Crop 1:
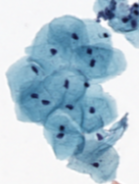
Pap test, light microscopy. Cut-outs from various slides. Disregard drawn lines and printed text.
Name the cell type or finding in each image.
Superficial squamous cell(s).
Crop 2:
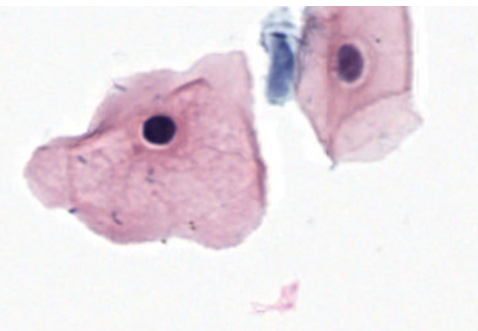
Interpretation: superficial squamous cell(s).
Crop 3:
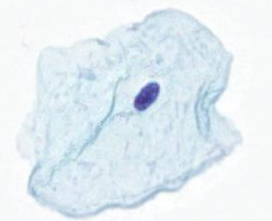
Read as superficial squamous cell(s).
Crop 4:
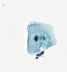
Seen here: intermediate squamous cell(s) (category: normal cellular component).
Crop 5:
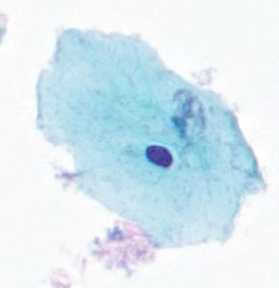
Intermediate squamous cell(s). Category: normal cellular component.